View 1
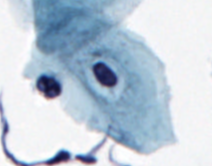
Gynecologic cytology (Pap test).
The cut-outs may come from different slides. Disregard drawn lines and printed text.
Read as intermediate squamous cell(s).
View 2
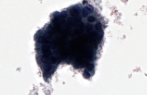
Seen here: HSIL (category: epithelial cell abnormality, squamous).